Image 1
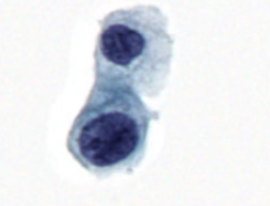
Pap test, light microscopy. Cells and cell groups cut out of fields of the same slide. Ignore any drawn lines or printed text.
High-grade squamous intraepithelial lesion (HSIL).
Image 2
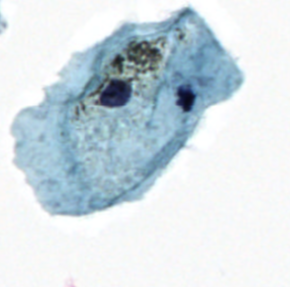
This shows intermediate squamous cell(s).
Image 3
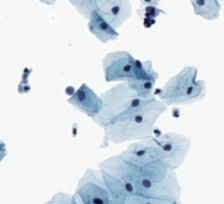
Intermediate squamous cell(s). Category: normal cellular component.
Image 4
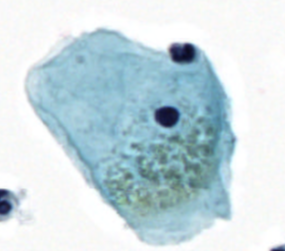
Seen here: superficial squamous cell(s) (category: normal cellular component).
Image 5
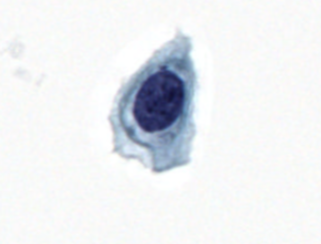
Seen here: high-grade squamous intraepithelial lesion (HSIL) (category: epithelial cell abnormality, squamous).